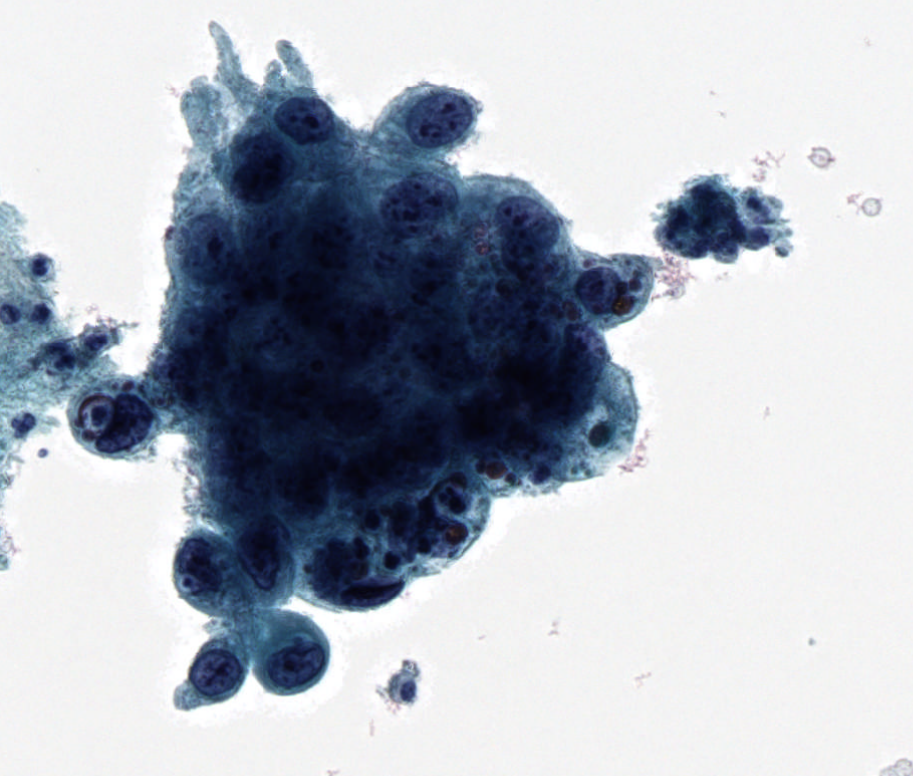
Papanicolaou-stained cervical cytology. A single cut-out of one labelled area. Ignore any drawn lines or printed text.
{"finding": "HSIL", "category": "epithelial cell abnormality, squamous"}